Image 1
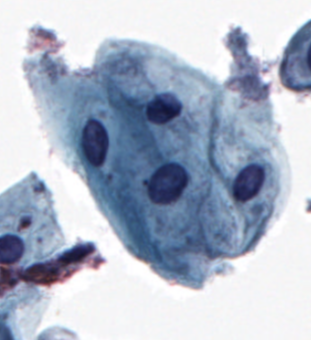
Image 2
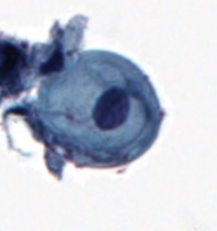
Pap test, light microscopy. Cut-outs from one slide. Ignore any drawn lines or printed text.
Image 1: intermediate squamous cell(s)
Image 2: atypical squamous cells of undetermined significance (ASC-US)